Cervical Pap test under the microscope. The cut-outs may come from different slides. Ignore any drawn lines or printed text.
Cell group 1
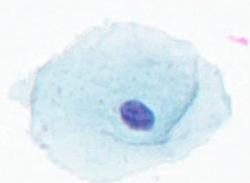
Intermediate squamous cell(s).
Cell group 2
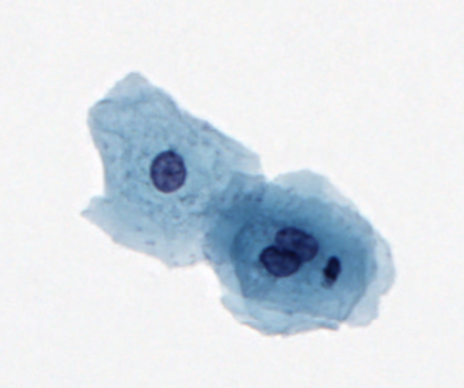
Intermediate squamous cell(s). Category: normal cellular component.
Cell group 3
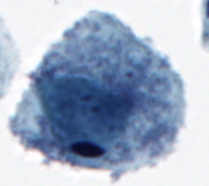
Seen here: Gardnerella vaginalis (category: organism).
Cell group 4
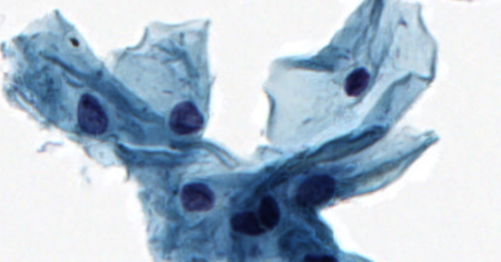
This shows ASC-US.
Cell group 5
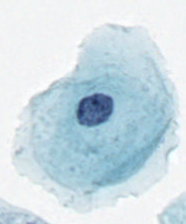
This shows intermediate squamous cell(s).
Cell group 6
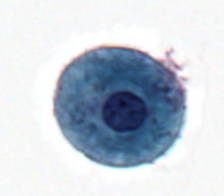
Interpretation: parabasal cell(s).
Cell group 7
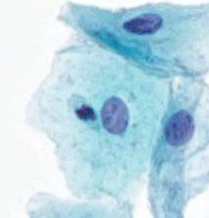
Intermediate squamous cell(s).
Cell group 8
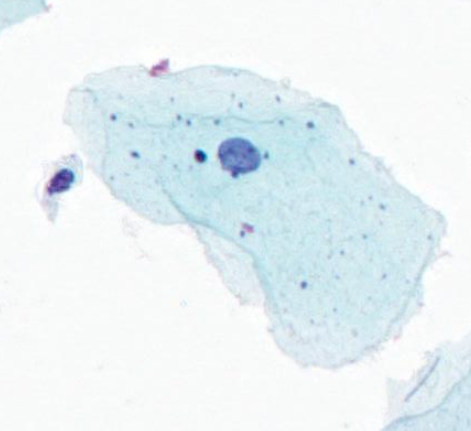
Intermediate squamous cell(s). Category: normal cellular component.